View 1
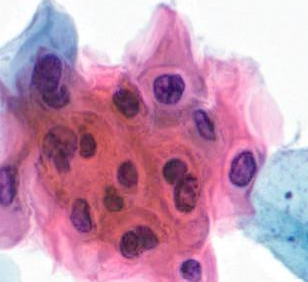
Cervical Pap test under the microscope.
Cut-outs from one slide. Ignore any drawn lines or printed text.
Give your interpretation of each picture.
The finding here is LSIL.
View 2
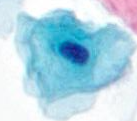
Intermediate squamous cell(s). Category: normal cellular component.
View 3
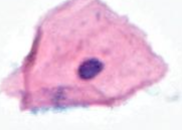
The finding here is superficial squamous cell(s).